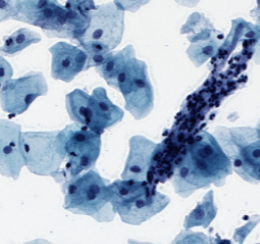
Gynecologic cytology (Pap test).
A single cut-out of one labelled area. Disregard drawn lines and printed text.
Seen here: intermediate squamous cell(s) (category: normal cellular component).